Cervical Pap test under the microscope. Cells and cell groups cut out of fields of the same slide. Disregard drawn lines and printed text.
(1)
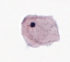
Interpretation: superficial squamous cell(s).
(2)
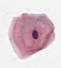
Read as superficial squamous cell(s).